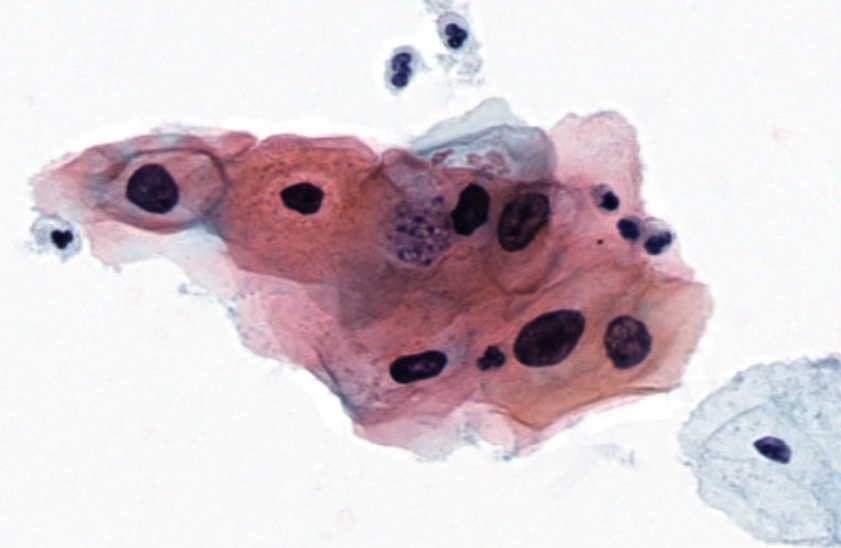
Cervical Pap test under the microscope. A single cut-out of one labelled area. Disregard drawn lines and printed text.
This shows LSIL.